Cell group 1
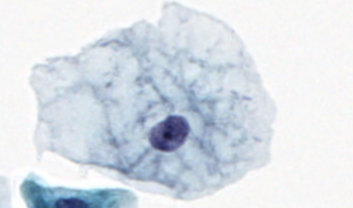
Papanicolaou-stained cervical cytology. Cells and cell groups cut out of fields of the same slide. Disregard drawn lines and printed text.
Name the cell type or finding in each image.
Seen here: intermediate squamous cell(s) (category: normal cellular component).
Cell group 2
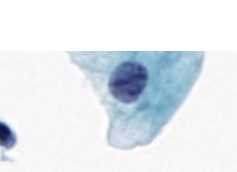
Read as intermediate squamous cell(s).
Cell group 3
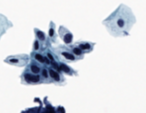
Interpretation: HSIL.
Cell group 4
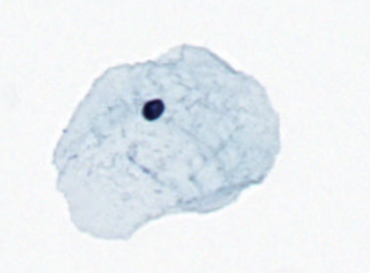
Interpretation: superficial squamous cell(s).
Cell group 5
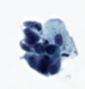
The finding here is atypical squamous cells, cannot exclude HSIL (ASC-H).